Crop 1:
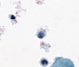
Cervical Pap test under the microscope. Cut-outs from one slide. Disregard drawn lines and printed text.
Trichomonas vaginalis. Category: organism.
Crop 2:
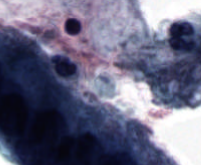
Interpretation: Trichomonas vaginalis.
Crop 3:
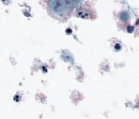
This shows Trichomonas vaginalis.
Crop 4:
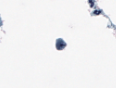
Read as Trichomonas vaginalis.